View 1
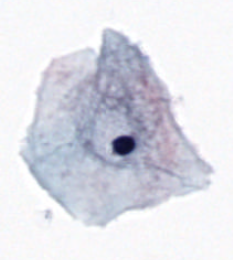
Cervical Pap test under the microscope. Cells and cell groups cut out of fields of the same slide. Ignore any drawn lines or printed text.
Seen here: superficial squamous cell(s) (category: normal cellular component).
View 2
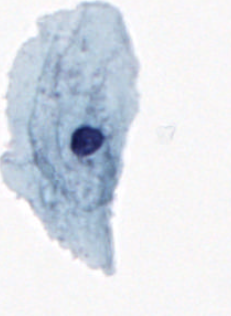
Read as intermediate squamous cell(s).
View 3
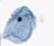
Superficial squamous cell(s). Category: normal cellular component.
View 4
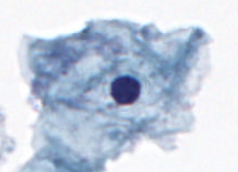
The finding here is intermediate squamous cell(s).
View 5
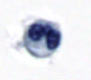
Polymorphonuclear neutrophil(s).
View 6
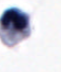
This shows polymorphonuclear neutrophil(s).